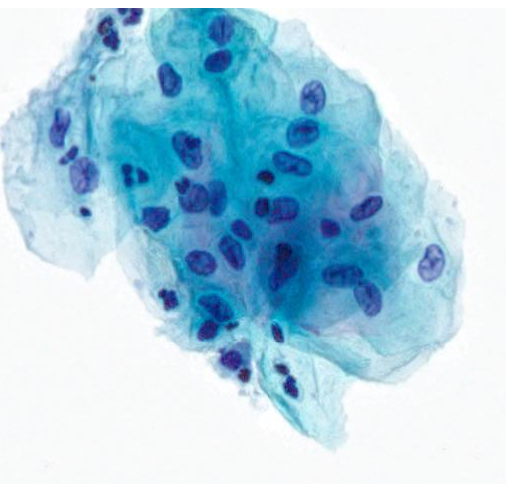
Gynecologic cytology (Pap test).
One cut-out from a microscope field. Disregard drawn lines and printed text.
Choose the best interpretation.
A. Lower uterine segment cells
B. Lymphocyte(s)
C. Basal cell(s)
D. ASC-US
D. ASC-US